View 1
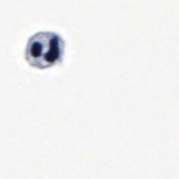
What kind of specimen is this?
Cervical cytology, Papanicolaou stain.
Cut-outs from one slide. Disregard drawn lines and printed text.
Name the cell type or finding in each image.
This shows neutrophil(s).
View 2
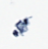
The finding here is neutrophil(s).
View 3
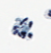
Interpretation: neutrophil(s).
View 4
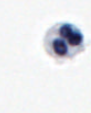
Neutrophil(s).